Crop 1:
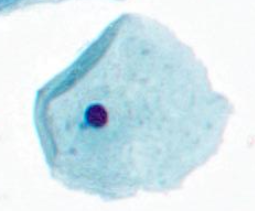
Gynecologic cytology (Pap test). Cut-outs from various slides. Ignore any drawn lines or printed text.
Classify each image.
Interpretation: superficial squamous cell(s).
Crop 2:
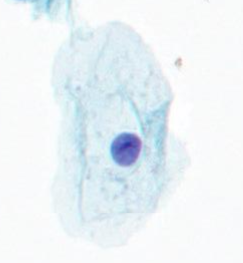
Intermediate squamous cell(s). Category: normal cellular component.
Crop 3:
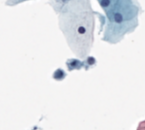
Trichomonas vaginalis.
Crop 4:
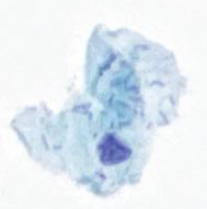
Interpretation: intermediate squamous cell(s).
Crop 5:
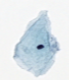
This shows superficial squamous cell(s).